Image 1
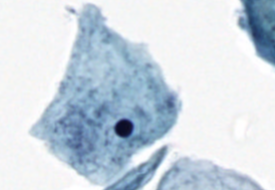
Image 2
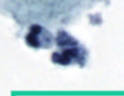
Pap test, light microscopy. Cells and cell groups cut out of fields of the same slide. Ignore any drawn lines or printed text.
Image 1: superficial squamous cell(s)
Image 2: neutrophil(s)